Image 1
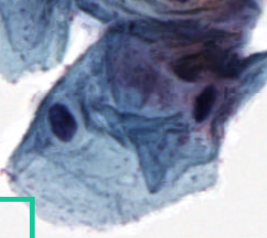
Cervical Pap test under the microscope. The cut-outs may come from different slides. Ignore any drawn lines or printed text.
{"finding": "intermediate squamous cell(s)", "category": "normal cellular component"}
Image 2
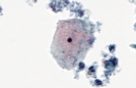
{"finding": "superficial squamous cell(s)", "category": "normal cellular component"}
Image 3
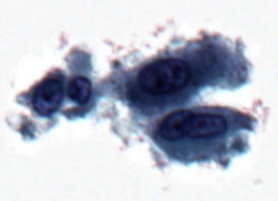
{"finding": "atypical glandular cells, NOS", "category": "epithelial cell abnormality, glandular"}
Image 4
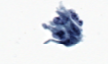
{"finding": "atypical endocervical cells, NOS", "category": "epithelial cell abnormality, glandular"}
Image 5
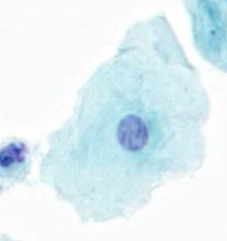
{"finding": "ASC-US", "category": "epithelial cell abnormality, squamous"}
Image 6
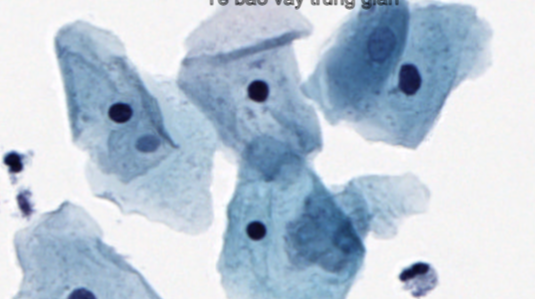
{"finding": "superficial squamous cell(s)", "category": "normal cellular component"}